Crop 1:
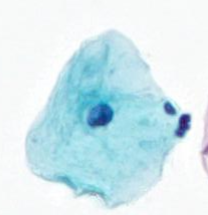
Pap test, light microscopy.
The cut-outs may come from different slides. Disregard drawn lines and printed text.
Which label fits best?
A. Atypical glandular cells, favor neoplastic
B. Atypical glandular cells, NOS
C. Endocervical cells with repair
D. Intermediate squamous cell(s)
D. Intermediate squamous cell(s)
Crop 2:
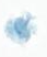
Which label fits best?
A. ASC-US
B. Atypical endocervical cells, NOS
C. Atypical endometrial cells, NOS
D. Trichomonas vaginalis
D. Trichomonas vaginalis